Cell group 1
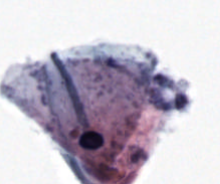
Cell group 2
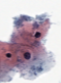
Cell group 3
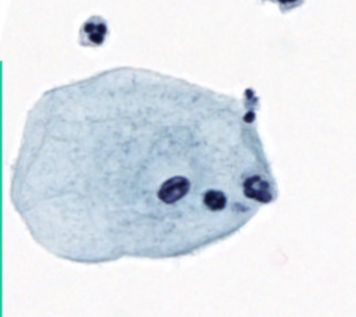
Cervical Pap test under the microscope.
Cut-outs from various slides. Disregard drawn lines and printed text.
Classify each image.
Cell group 1: superficial squamous cell(s)
Cell group 2: Gardnerella vaginalis (shift in flora suggestive of bacterial vaginosis)
Cell group 3: intermediate squamous cell(s)